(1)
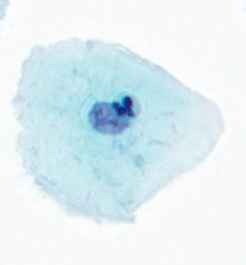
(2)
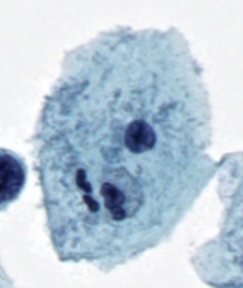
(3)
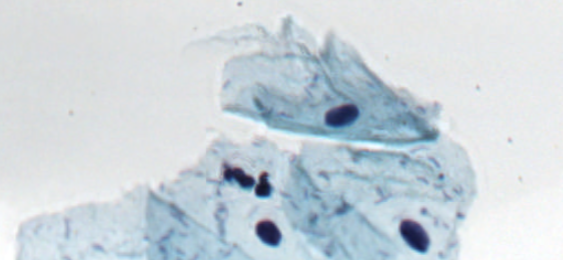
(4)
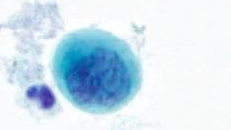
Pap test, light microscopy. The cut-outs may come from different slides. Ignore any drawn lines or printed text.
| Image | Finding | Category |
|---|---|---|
| 1 | intermediate squamous cell(s) | normal cellular component |
| 2 | intermediate squamous cell(s) | normal cellular component |
| 3 | intermediate squamous cell(s) | normal cellular component |
| 4 | high-grade squamous intraepithelial lesion (HSIL) | epithelial cell abnormality, squamous |